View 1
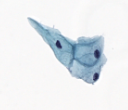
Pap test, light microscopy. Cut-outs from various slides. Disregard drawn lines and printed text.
Finding: superficial squamous cell(s)
Category: normal cellular component
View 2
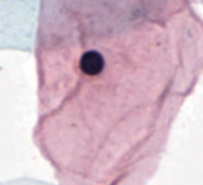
Finding: superficial squamous cell(s)
Category: normal cellular component
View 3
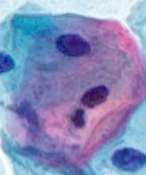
Finding: keratotic change
Category: non-neoplastic finding
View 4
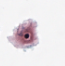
Finding: squamous cell(s) with a perinuclear halo
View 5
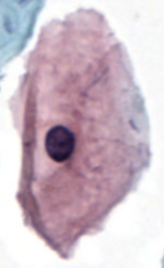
Finding: superficial squamous cell(s)
Category: normal cellular component
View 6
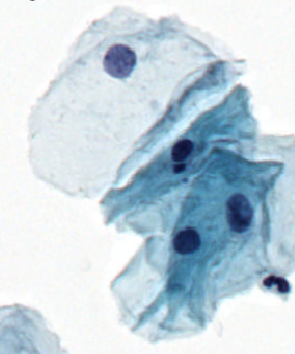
Finding: intermediate squamous cell(s)
Category: normal cellular component
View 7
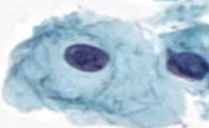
Finding: intermediate squamous cell(s)
Category: normal cellular component
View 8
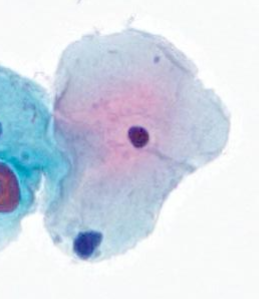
Finding: superficial squamous cell(s)
Category: normal cellular component